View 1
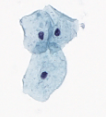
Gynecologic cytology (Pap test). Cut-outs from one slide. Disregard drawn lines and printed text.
Finding: superficial squamous cell(s)
Category: normal cellular component
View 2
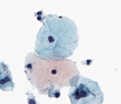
Finding: superficial squamous cell(s)
Category: normal cellular component
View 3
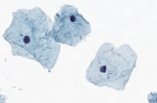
Finding: superficial squamous cell(s)
Category: normal cellular component
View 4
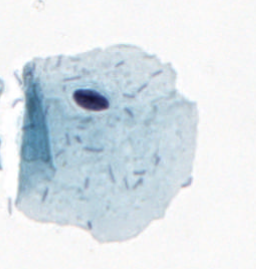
Finding: superficial squamous cell(s)
Category: normal cellular component
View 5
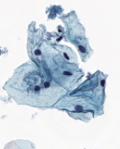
Finding: superficial squamous cell(s)
Category: normal cellular component
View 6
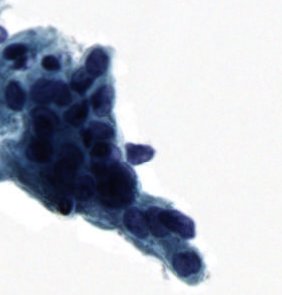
Finding: endocervical glandular cell(s)
Category: normal cellular component
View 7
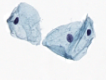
Finding: superficial squamous cell(s)
Category: normal cellular component
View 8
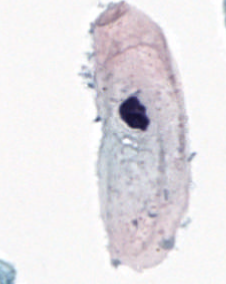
Finding: superficial squamous cell(s)
Category: normal cellular component